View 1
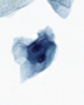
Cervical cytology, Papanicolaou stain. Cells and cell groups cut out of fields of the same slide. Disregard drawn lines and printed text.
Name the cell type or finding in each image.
Interpretation: ASC-US.
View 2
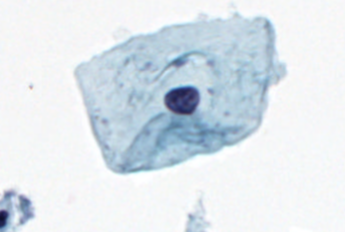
This shows intermediate squamous cell(s).
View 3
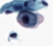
Interpretation: ASC-US.